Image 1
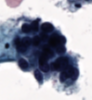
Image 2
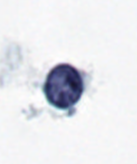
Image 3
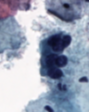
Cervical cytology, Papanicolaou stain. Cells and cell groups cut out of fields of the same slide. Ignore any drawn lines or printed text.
Image 1: atypical endocervical cells, not otherwise specified
Image 2: lymphocyte(s)
Image 3: endocervical cell(s)